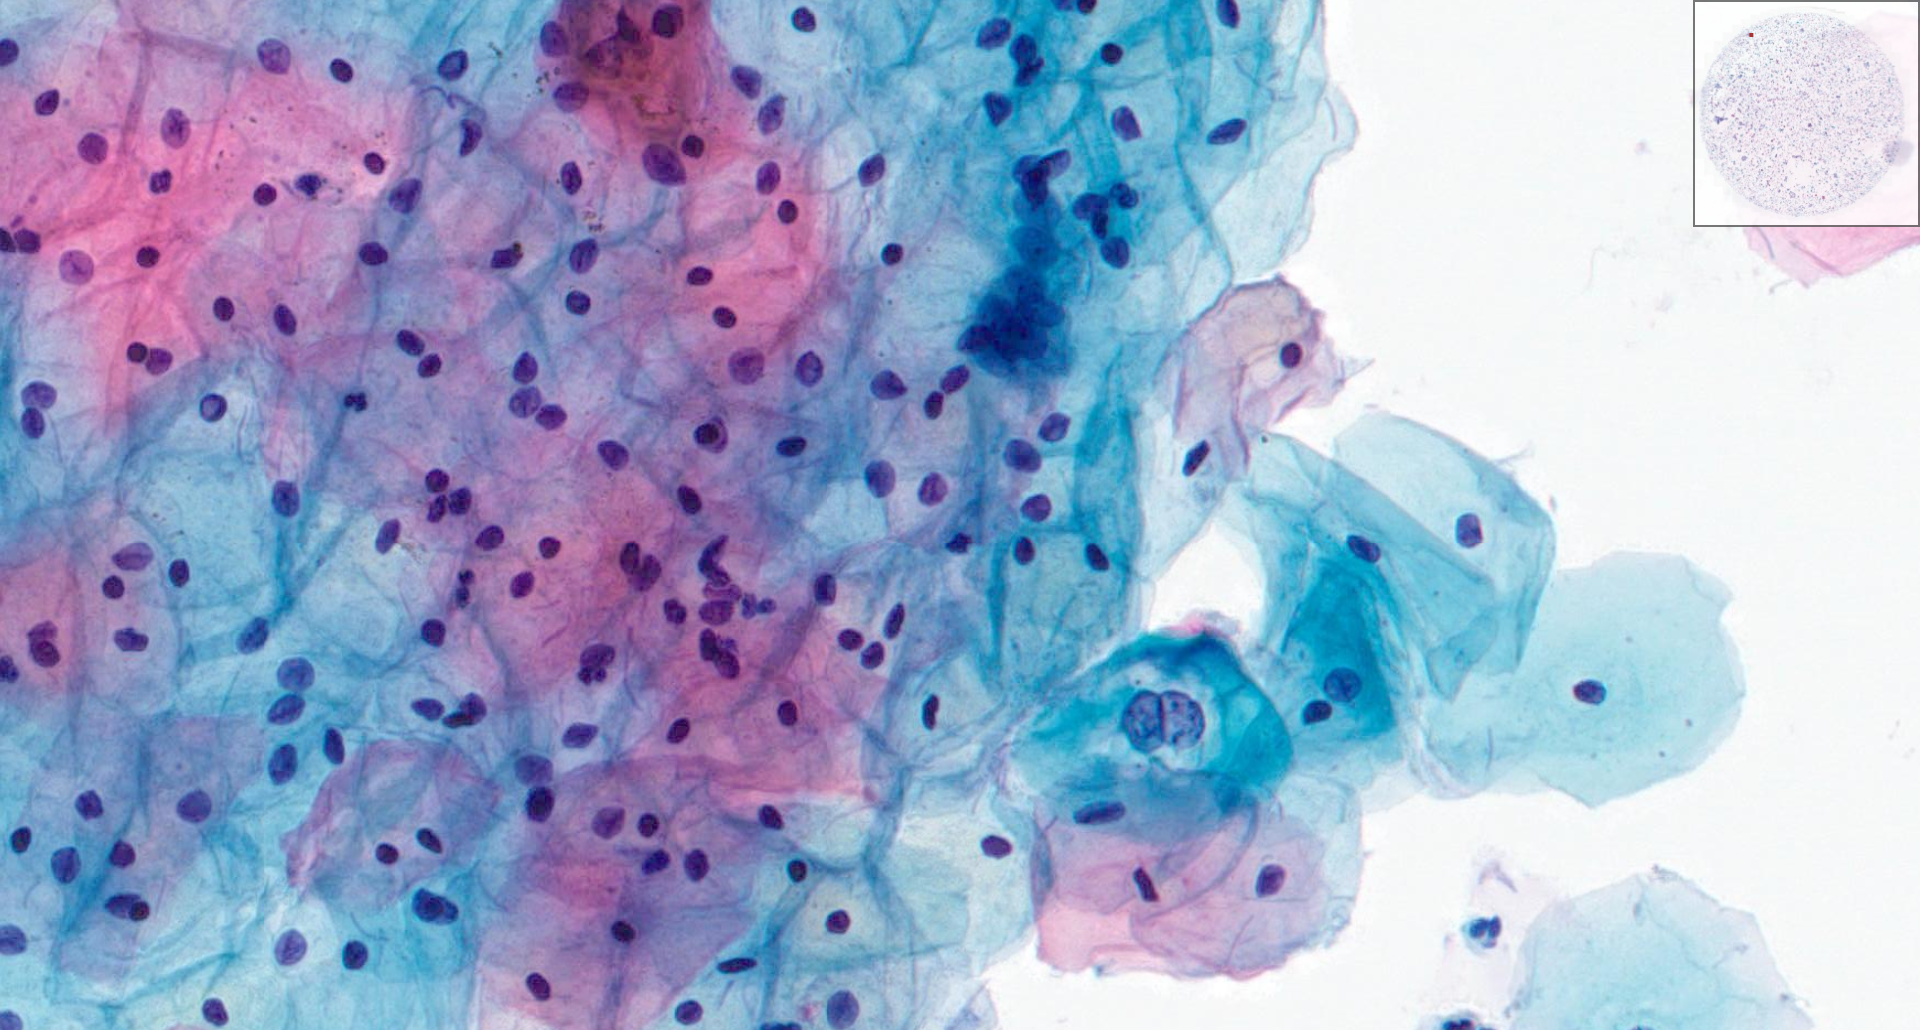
Pap test, light microscopy.
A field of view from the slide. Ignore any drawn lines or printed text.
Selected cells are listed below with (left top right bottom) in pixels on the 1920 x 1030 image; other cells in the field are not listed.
Cellular changes consistent with herpes simplex virus at (1028 609 1291 829)